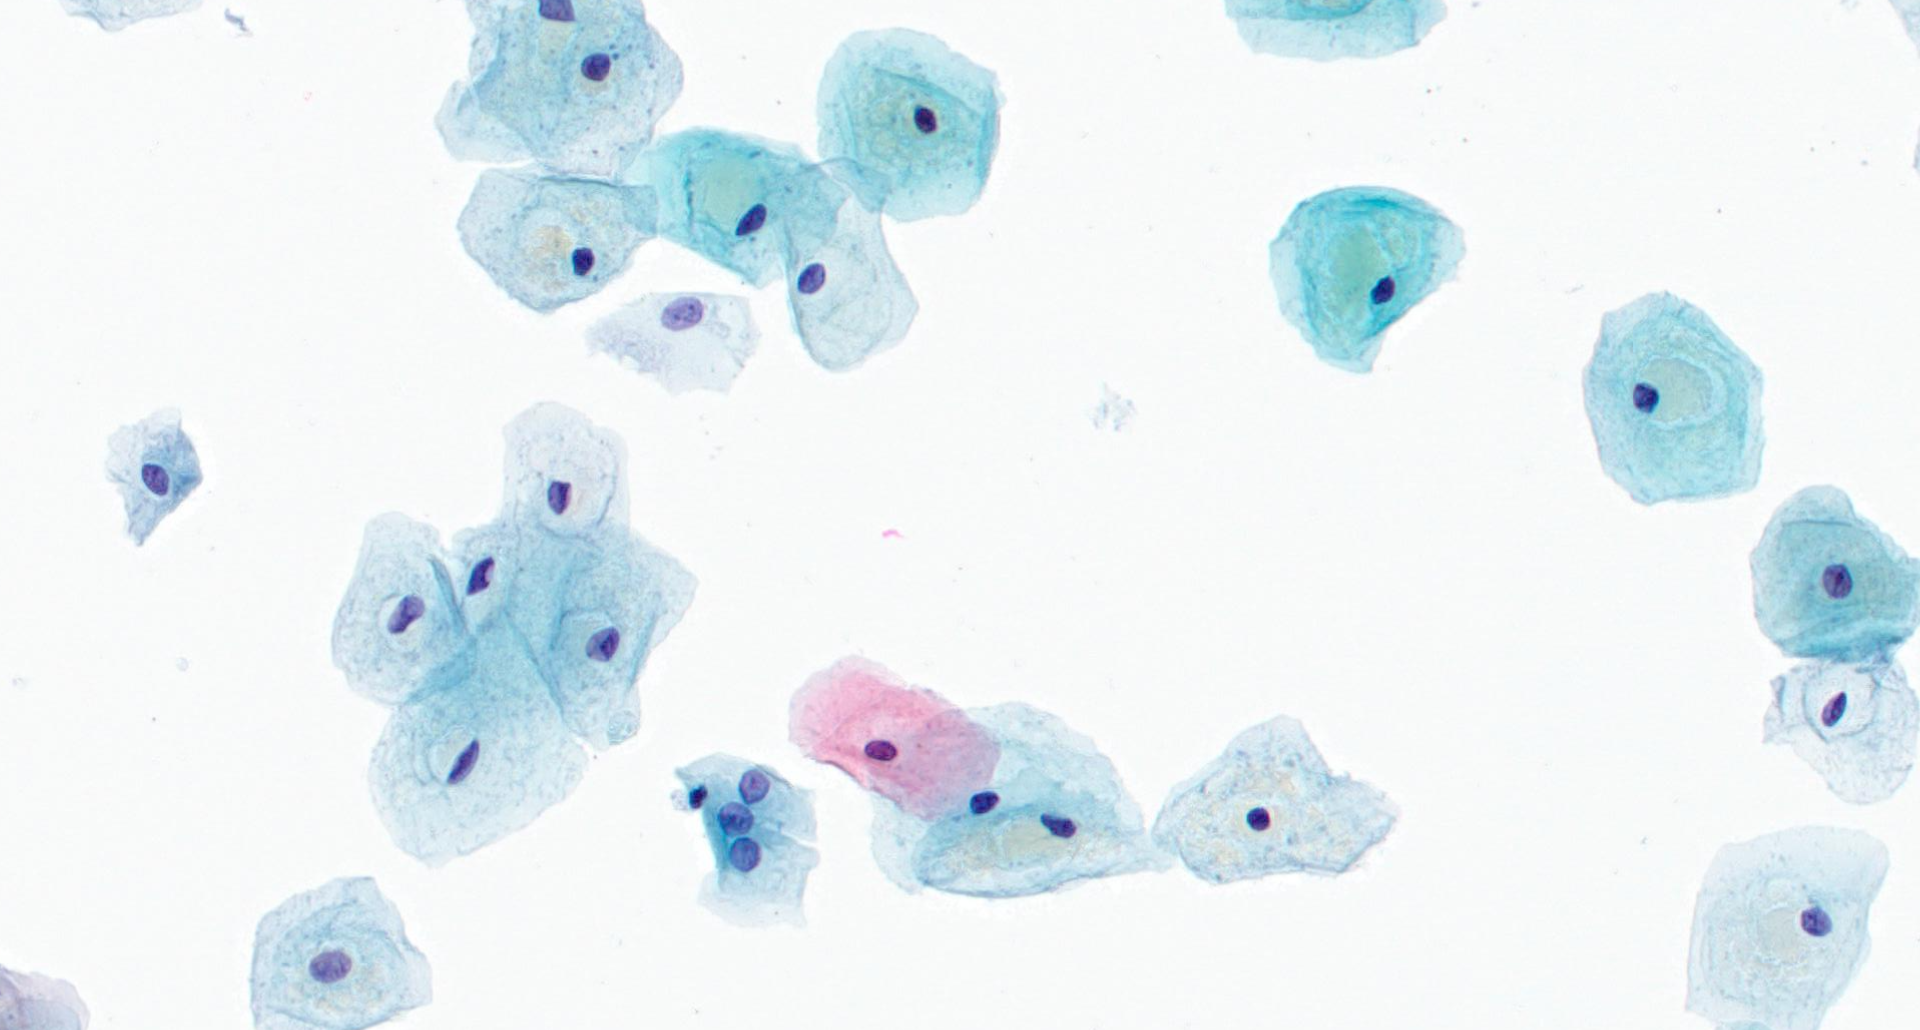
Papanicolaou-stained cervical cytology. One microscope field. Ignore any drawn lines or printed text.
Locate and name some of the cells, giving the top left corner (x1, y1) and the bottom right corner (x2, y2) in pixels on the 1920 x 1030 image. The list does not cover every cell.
- x1=301, y1=389, x2=707, y2=897: intermediate squamous cell(s)
- x1=446, y1=149, x2=676, y2=320: intermediate squamous cell(s)
- x1=776, y1=633, x2=1033, y2=832: superficial squamous cell(s)
- x1=798, y1=21, x2=1017, y2=238: superficial squamous cell(s)
- x1=1130, y1=683, x2=1457, y2=920: superficial squamous cell(s)
- x1=1244, y1=146, x2=1482, y2=389: superficial squamous cell(s)
- x1=1565, y1=267, x2=1804, y2=531: superficial squamous cell(s)
- x1=1647, y1=803, x2=1920, y2=1030: intermediate squamous cell(s)
- x1=1730, y1=460, x2=1920, y2=693: intermediate squamous cell(s)